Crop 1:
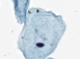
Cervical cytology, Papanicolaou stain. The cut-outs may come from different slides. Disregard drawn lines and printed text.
{"finding": "superficial squamous cell(s)", "category": "normal cellular component"}
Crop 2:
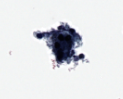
{"finding": "ASC-H", "category": "epithelial cell abnormality, squamous"}